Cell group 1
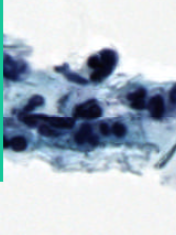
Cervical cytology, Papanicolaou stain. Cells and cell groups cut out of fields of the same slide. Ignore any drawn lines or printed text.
Neutrophil(s).
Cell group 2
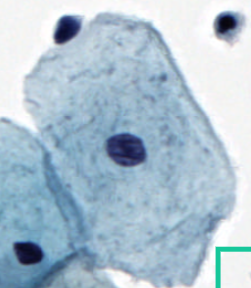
Interpretation: intermediate squamous cell(s).
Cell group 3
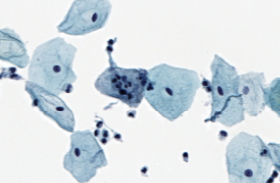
The finding here is intermediate squamous cell(s).
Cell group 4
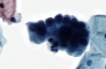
Endocervical cell(s).
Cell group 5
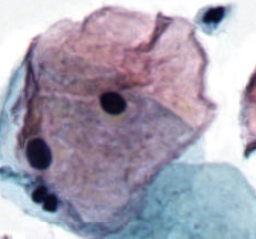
Read as superficial squamous cell(s).
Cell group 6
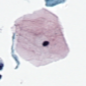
This shows superficial squamous cell(s).
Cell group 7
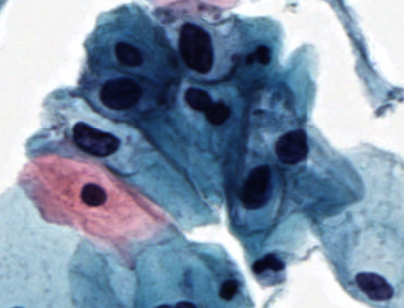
This shows LSIL.
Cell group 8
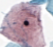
This shows superficial squamous cell(s).